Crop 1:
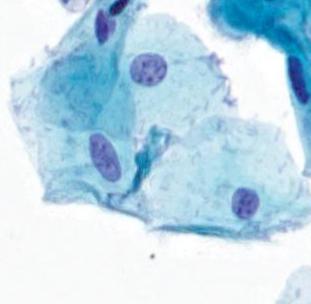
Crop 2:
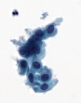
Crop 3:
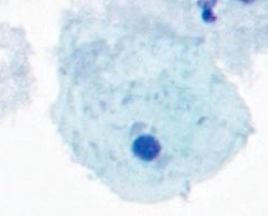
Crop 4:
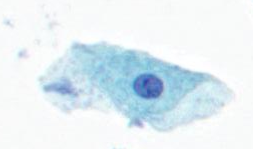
Gynecologic cytology (Pap test).
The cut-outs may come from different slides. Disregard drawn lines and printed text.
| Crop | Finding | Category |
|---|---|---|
| 1 | intermediate squamous cell(s) | normal cellular component |
| 2 | parabasal cell(s) | normal cellular component |
| 3 | superficial squamous cell(s) | normal cellular component |
| 4 | intermediate squamous cell(s) | normal cellular component |